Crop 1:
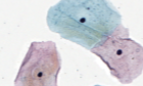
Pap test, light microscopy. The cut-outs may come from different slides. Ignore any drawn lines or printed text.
The finding here is superficial squamous cell(s).
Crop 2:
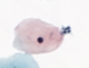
The finding here is superficial squamous cell(s).
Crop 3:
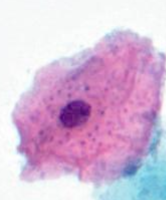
Read as superficial squamous cell(s).
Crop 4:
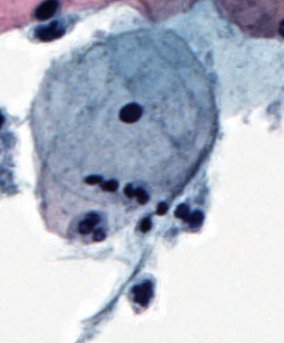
Gardnerella vaginalis.
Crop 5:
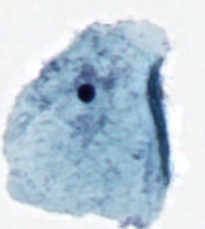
Superficial squamous cell(s). Category: normal cellular component.